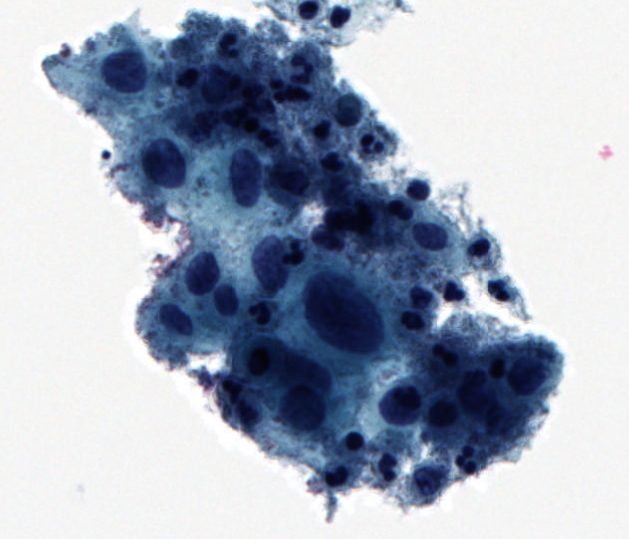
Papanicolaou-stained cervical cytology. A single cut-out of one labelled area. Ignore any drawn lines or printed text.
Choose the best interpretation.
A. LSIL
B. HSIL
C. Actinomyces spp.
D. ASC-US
B. HSIL